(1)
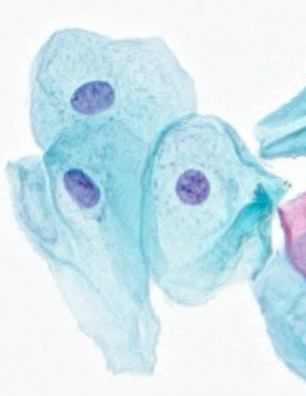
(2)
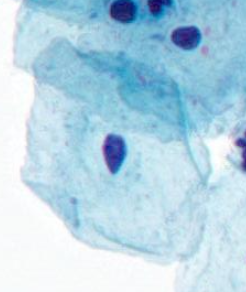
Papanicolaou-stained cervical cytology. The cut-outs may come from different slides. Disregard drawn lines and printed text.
Image 1: intermediate squamous cell(s)
Image 2: intermediate squamous cell(s)